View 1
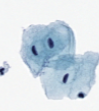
Cervical Pap test under the microscope.
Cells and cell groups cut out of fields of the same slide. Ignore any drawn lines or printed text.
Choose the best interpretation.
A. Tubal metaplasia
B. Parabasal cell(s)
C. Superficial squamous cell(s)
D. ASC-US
C. Superficial squamous cell(s)
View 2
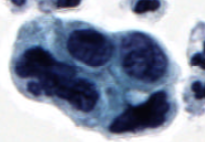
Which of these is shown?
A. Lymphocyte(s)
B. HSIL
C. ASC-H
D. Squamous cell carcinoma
B. HSIL